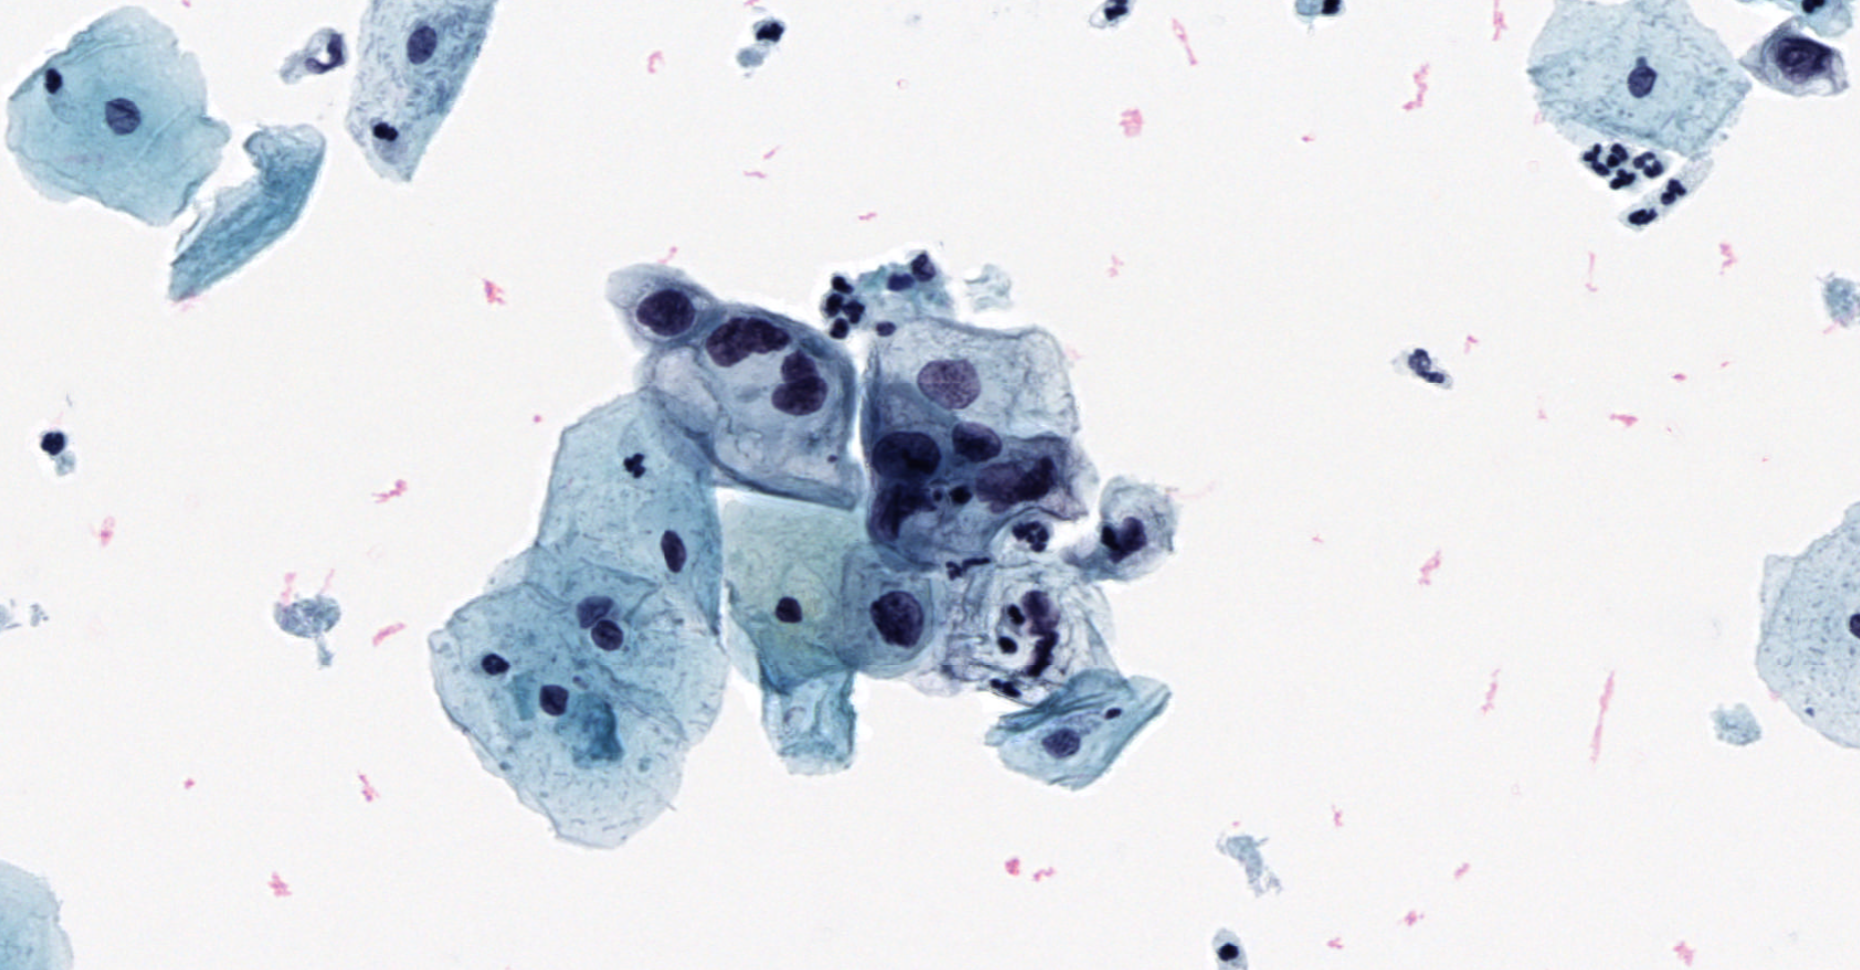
Gynecologic cytology (Pap test).
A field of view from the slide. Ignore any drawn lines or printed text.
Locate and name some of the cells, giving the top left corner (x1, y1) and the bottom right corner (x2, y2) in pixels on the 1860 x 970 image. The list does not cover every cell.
- x1=0, y1=0, x2=269, y2=270: intermediate squamous cell(s)
- x1=277, y1=0, x2=553, y2=191: intermediate squamous cell(s)
- x1=518, y1=230, x2=1303, y2=764: LSIL
- x1=535, y1=386, x2=736, y2=639: intermediate squamous cell(s)